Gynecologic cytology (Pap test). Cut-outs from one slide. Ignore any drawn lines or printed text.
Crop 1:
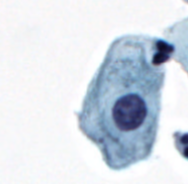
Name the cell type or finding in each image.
Intermediate squamous cell(s).
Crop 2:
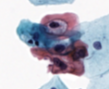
Read as low-grade squamous intraepithelial lesion (LSIL).
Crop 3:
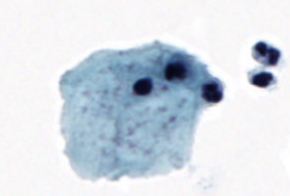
Interpretation: superficial squamous cell(s).
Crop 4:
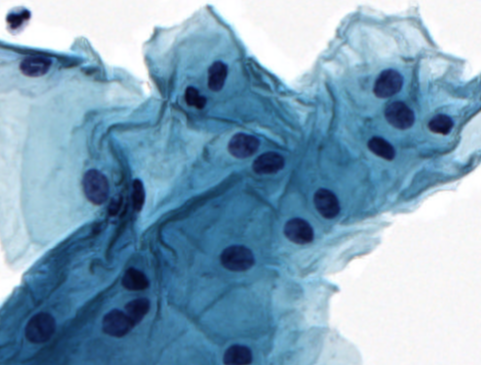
Interpretation: intermediate squamous cell(s).
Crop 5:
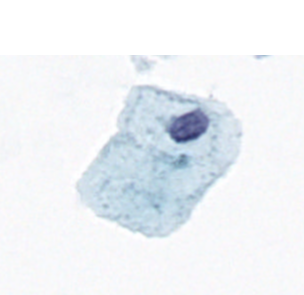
Seen here: intermediate squamous cell(s) (category: normal cellular component).